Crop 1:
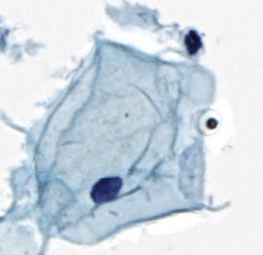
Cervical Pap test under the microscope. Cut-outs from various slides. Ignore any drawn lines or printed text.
Interpretation: intermediate squamous cell(s).
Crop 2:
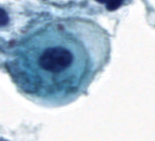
Parabasal cell(s).
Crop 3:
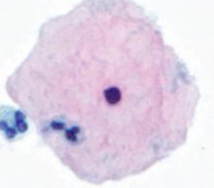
Superficial squamous cell(s). Category: normal cellular component.
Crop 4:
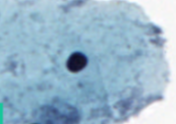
Interpretation: superficial squamous cell(s).
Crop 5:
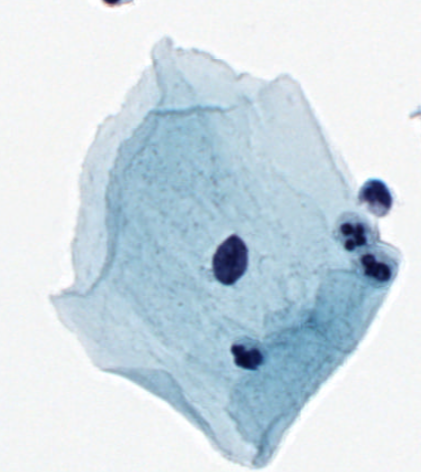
Intermediate squamous cell(s). Category: normal cellular component.
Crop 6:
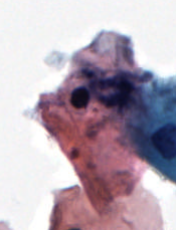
Seen here: superficial squamous cell(s) (category: normal cellular component).
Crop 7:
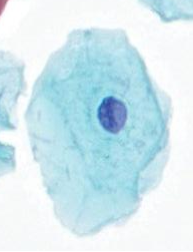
This shows intermediate squamous cell(s).
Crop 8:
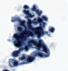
Interpretation: HSIL.